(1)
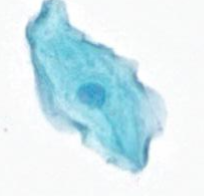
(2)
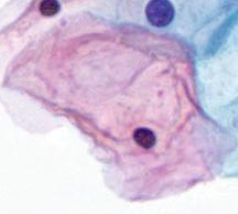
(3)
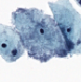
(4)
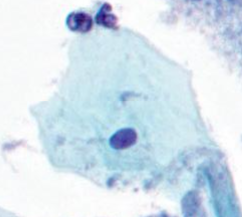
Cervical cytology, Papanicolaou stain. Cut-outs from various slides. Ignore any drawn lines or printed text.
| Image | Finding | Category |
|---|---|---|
| 1 | intermediate squamous cell(s) | normal cellular component |
| 2 | superficial squamous cell(s) | normal cellular component |
| 3 | shift in flora suggestive of bacterial vaginosis | organism |
| 4 | intermediate squamous cell(s) | normal cellular component |